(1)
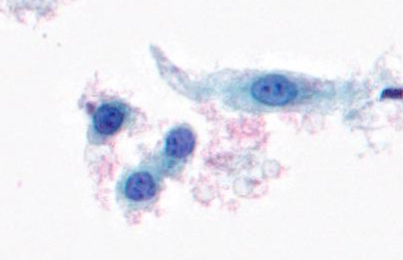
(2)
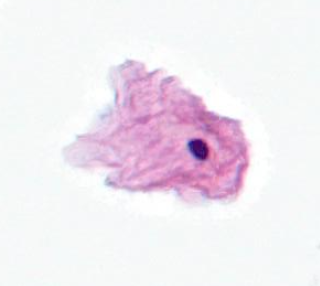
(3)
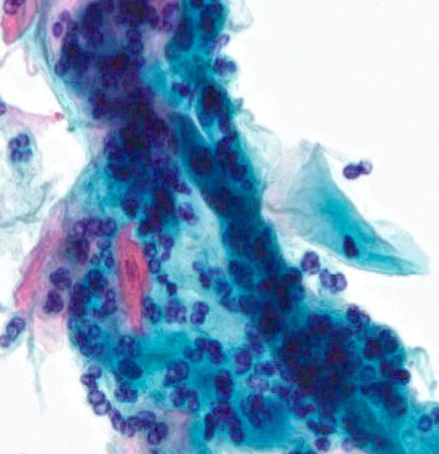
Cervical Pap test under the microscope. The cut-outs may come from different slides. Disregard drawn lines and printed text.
{"image_1": "HSIL", "image_2": "superficial squamous cell(s)", "image_3": "neutrophil(s)"}